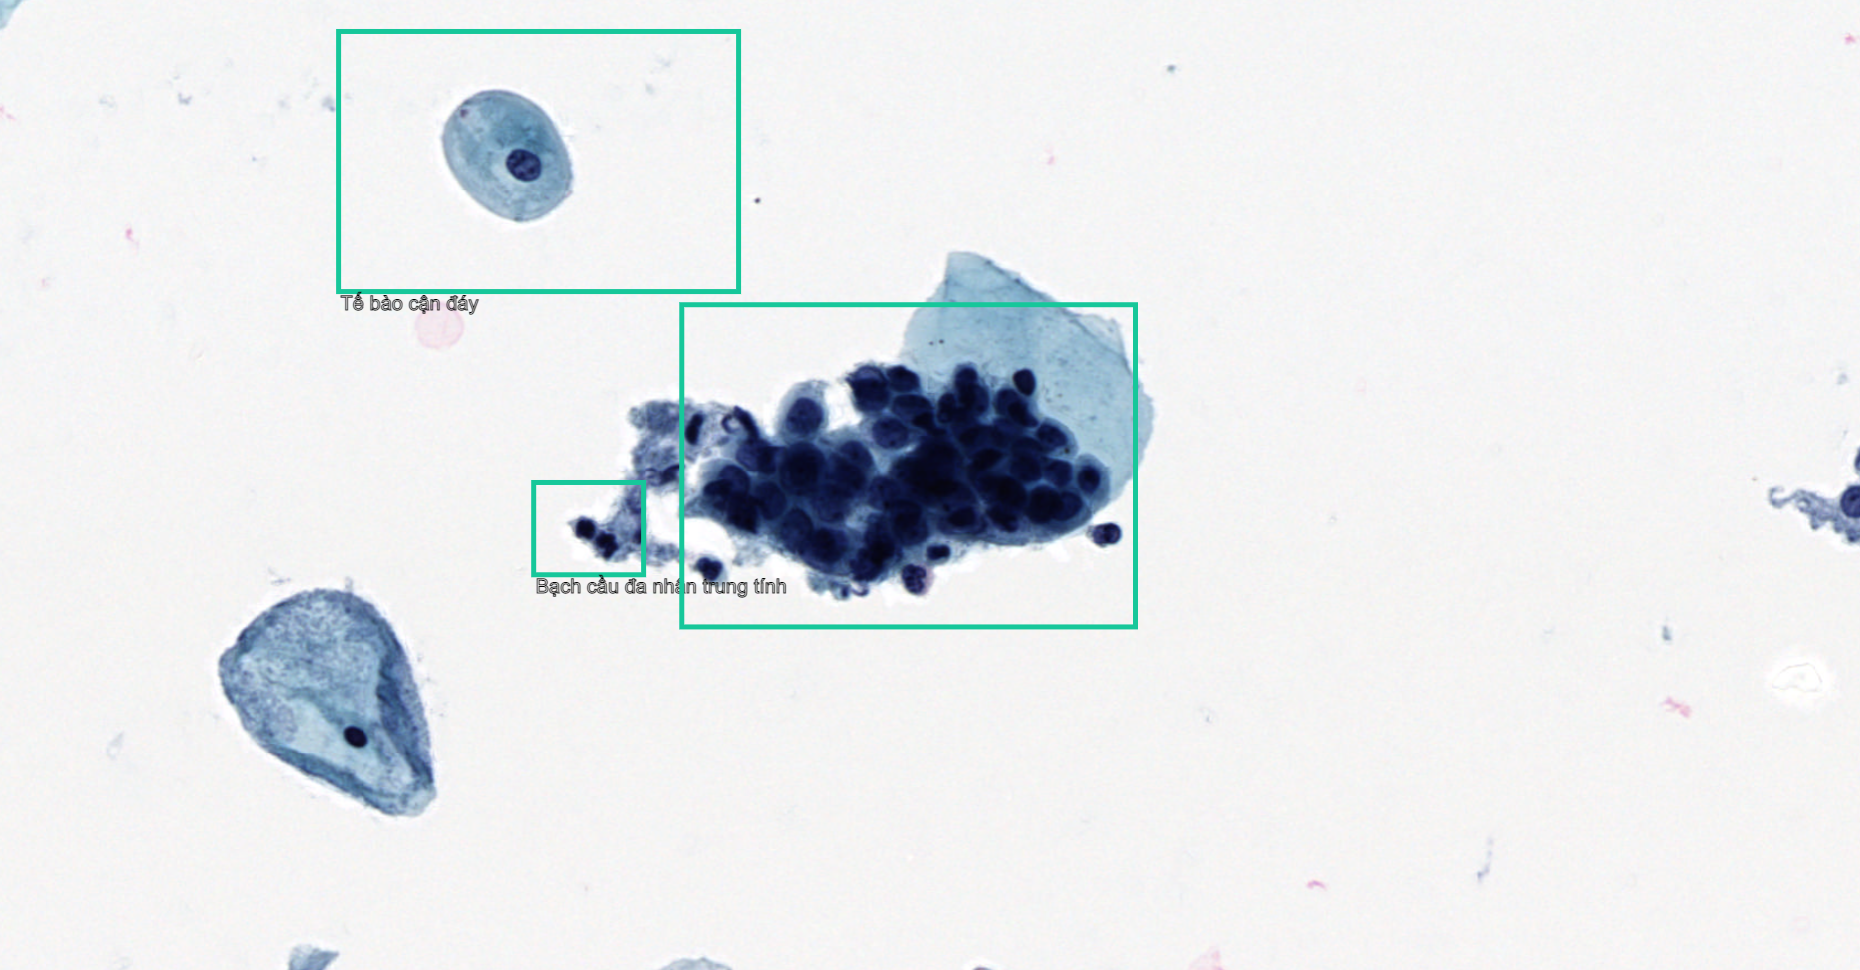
Pap test, light microscopy.
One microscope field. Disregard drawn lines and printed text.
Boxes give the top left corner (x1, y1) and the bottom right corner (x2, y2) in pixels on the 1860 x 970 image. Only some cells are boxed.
- x1=534, y1=482, x2=644, y2=575: neutrophil(s)
- x1=671, y1=532, x2=769, y2=624: neutrophil(s)
- x1=682, y1=305, x2=1136, y2=627: endocervical cell(s)
- x1=868, y1=512, x2=990, y2=622: neutrophil(s)
- x1=1058, y1=519, x2=1134, y2=617: neutrophil(s)